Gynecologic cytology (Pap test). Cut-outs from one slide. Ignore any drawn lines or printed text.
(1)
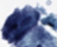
Read as Gardnerella vaginalis.
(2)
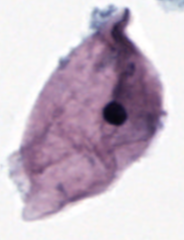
Superficial squamous cell(s). Category: normal cellular component.
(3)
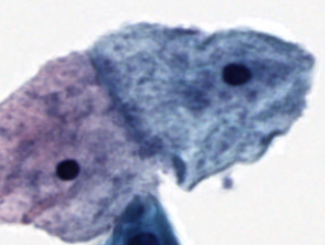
Seen here: Gardnerella vaginalis (category: organism).
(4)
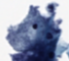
Seen here: Gardnerella vaginalis (category: organism).